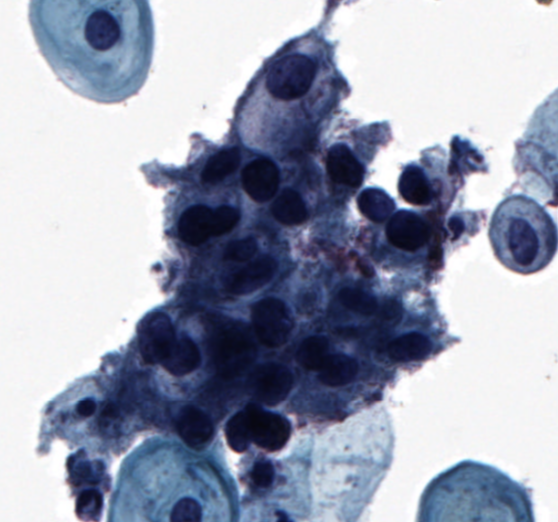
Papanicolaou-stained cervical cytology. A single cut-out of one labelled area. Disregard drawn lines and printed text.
LSIL. Category: epithelial cell abnormality, squamous.